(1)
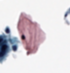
Cervical Pap test under the microscope.
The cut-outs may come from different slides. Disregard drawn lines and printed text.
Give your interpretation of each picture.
This shows superficial squamous cell(s).
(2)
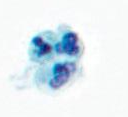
This shows polymorphonuclear neutrophil(s).
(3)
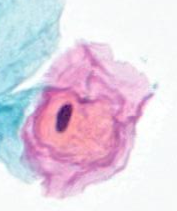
The finding here is superficial squamous cell(s).
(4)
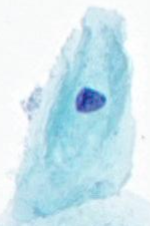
Read as intermediate squamous cell(s).
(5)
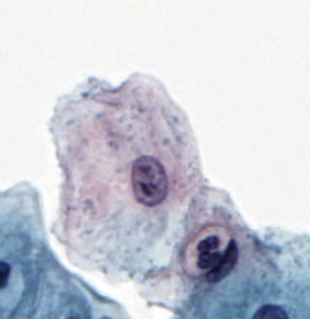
Read as intermediate squamous cell(s).
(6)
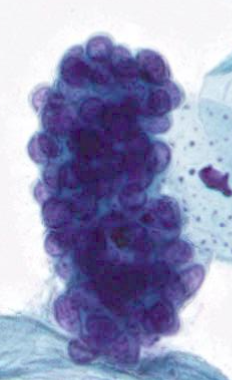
Read as endometrial cells.